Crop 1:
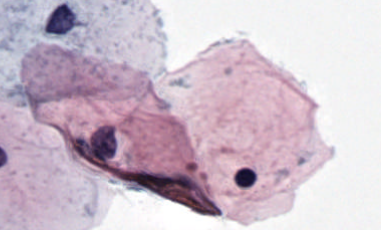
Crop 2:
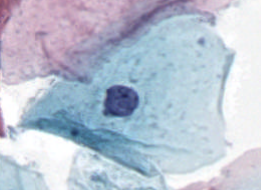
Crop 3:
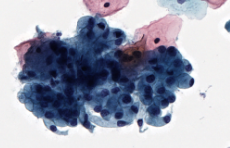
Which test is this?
Cervical Pap test under the microscope.
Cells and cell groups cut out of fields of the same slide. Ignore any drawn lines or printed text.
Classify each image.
Crop 1: superficial squamous cell(s)
Crop 2: intermediate squamous cell(s)
Crop 3: endocervical cell(s)